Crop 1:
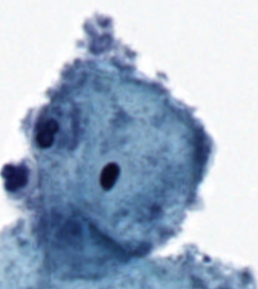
Gynecologic cytology (Pap test).
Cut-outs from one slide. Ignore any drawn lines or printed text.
{"finding": "superficial squamous cell(s)", "category": "normal cellular component"}
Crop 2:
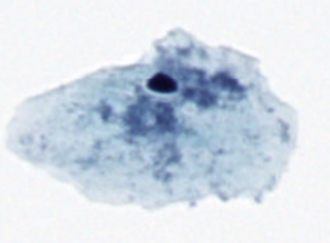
{"finding": "superficial squamous cell(s)", "category": "normal cellular component"}
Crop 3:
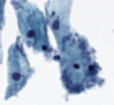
{"finding": "Gardnerella vaginalis", "category": "organism"}
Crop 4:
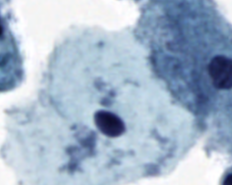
{"finding": "superficial squamous cell(s)", "category": "normal cellular component"}
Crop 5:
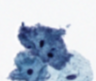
{"finding": "Gardnerella vaginalis", "category": "organism"}